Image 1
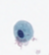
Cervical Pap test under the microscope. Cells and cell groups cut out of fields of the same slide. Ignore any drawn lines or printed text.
This shows parabasal cell(s).
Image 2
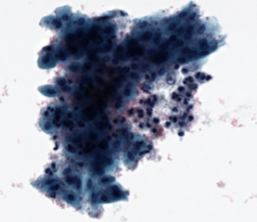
This shows parabasal cell(s).
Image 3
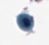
The finding here is basal cell(s).
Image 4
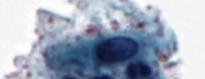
Squamous metaplasia. Category: non-neoplastic finding.
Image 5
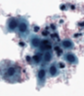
Parabasal cell(s).